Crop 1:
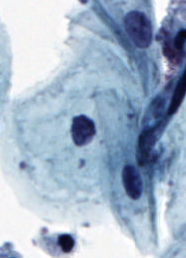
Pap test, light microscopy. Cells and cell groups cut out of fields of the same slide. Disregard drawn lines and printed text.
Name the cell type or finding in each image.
This shows intermediate squamous cell(s).
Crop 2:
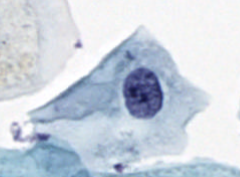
This shows atypical squamous cells of undetermined significance (ASC-US).
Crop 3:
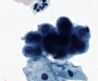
Interpretation: squamous metaplasia.
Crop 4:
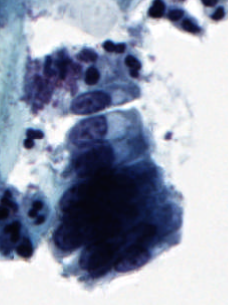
This shows endocervical cell(s).
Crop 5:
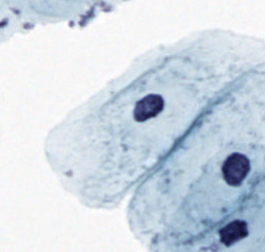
Seen here: superficial squamous cell(s) (category: normal cellular component).